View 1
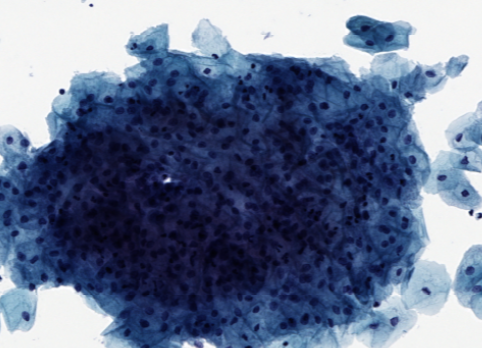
Pap test, light microscopy.
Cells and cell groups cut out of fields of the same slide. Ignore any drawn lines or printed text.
This shows intermediate squamous cell(s).
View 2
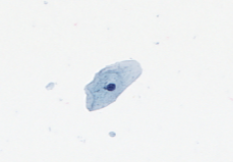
Intermediate squamous cell(s).
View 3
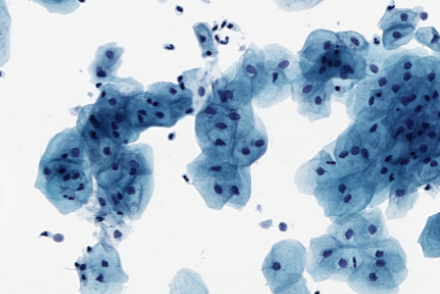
Seen here: intermediate squamous cell(s) (category: normal cellular component).
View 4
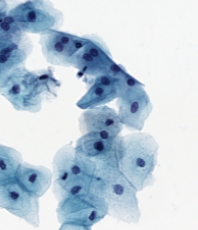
Intermediate squamous cell(s).